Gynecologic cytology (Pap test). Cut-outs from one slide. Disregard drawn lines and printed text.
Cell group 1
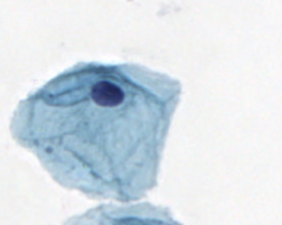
Read as intermediate squamous cell(s).
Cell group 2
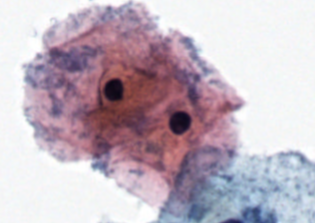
Interpretation: superficial squamous cell(s).
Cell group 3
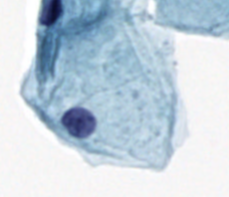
Seen here: intermediate squamous cell(s) (category: normal cellular component).
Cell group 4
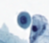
Seen here: parabasal cell(s) (category: normal cellular component).
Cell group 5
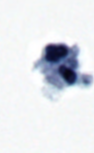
This shows neutrophil(s).